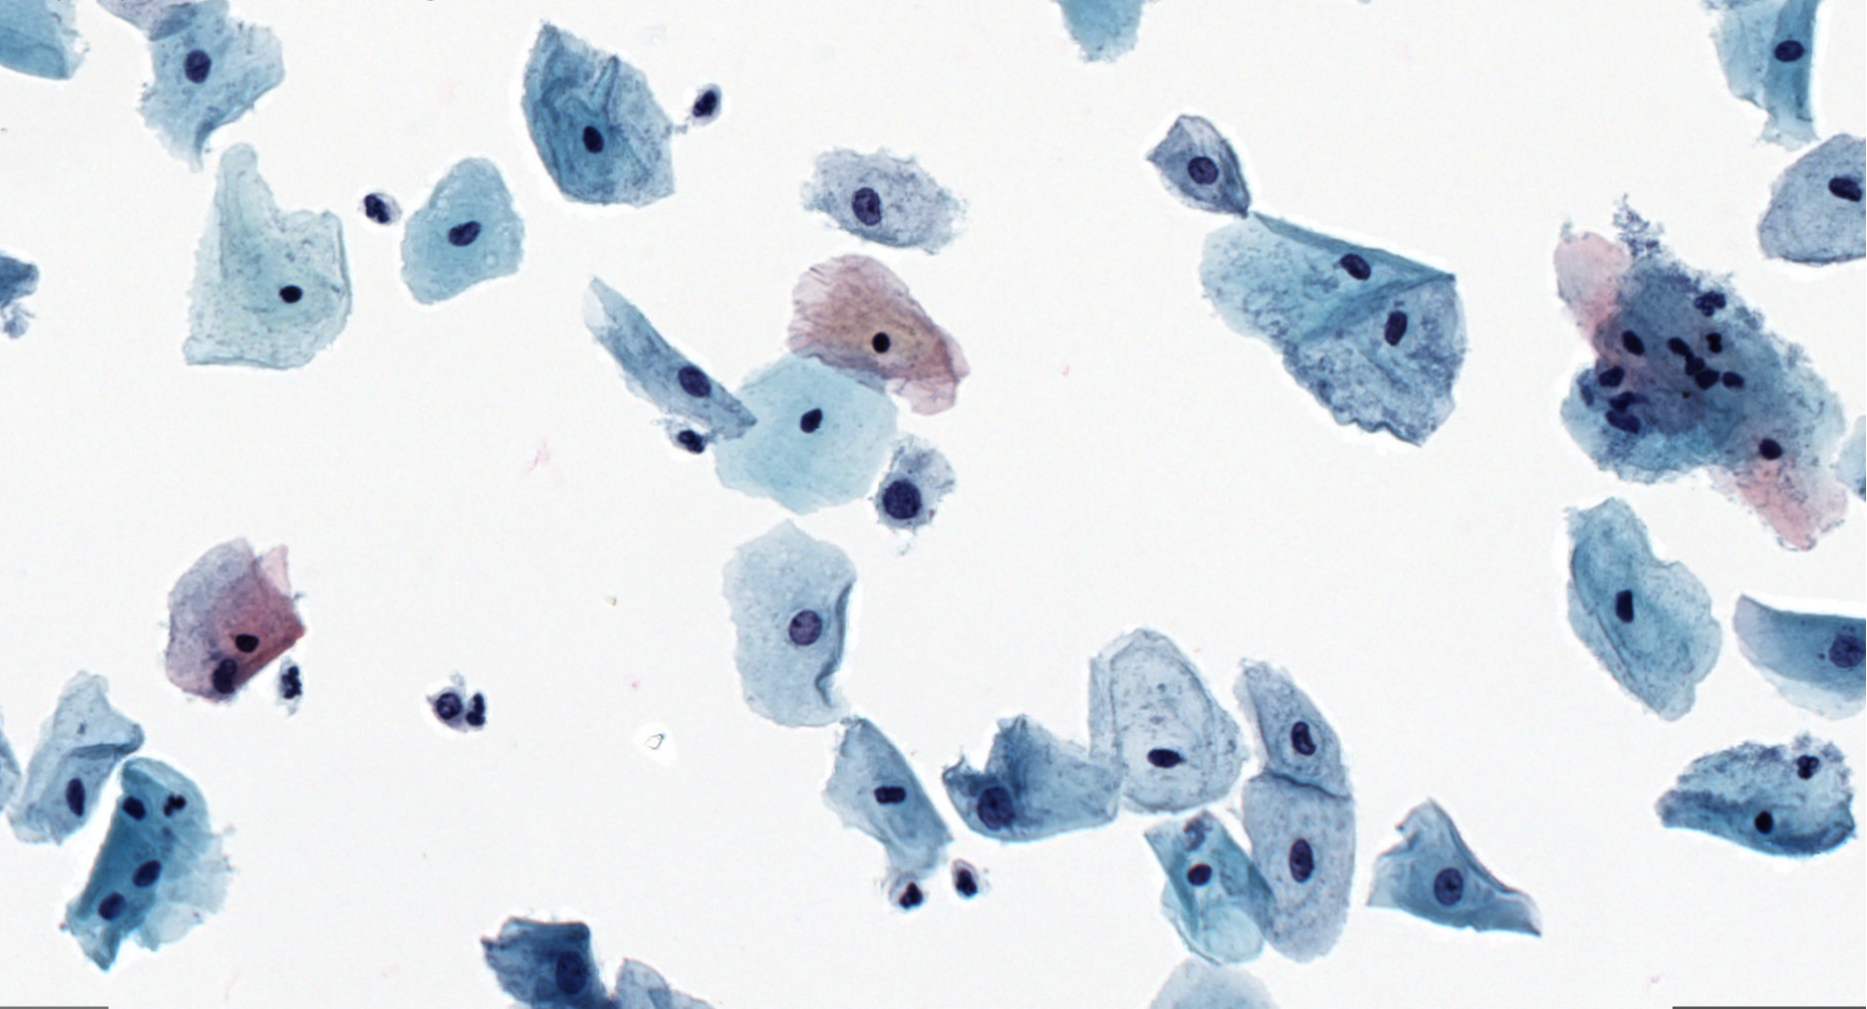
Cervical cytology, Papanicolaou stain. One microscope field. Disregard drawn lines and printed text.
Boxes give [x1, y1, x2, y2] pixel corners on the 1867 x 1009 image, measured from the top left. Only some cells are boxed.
1. Intermediate squamous cell(s): [475, 0, 702, 239]
2. Intermediate squamous cell(s): [674, 518, 892, 771]
3. Superficial squamous cell(s): [776, 251, 990, 409]
4. Intermediate squamous cell(s): [1054, 597, 1394, 1006]
5. Intermediate squamous cell(s): [1203, 211, 1501, 455]
6. Superficial squamous cell(s): [1543, 486, 1723, 709]